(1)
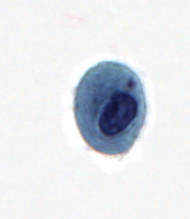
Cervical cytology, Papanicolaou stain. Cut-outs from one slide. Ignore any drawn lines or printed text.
The finding here is atypical squamous cells, cannot exclude HSIL (ASC-H).
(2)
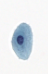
Interpretation: parabasal cell(s).
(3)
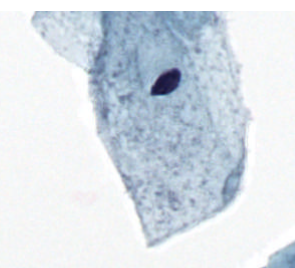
Interpretation: superficial squamous cell(s).
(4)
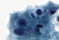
This shows low-grade squamous intraepithelial lesion (LSIL).
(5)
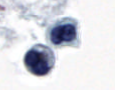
Interpretation: HSIL.